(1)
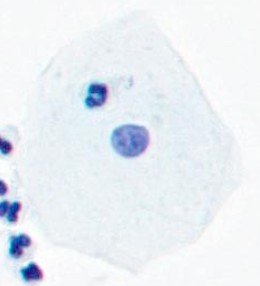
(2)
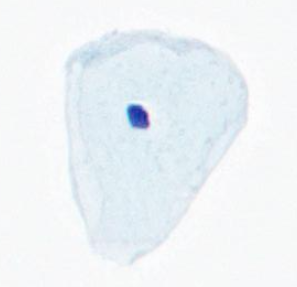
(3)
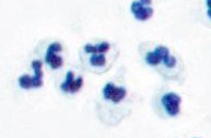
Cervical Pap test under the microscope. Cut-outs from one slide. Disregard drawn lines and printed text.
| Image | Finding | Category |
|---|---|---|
| 1 | intermediate squamous cell(s) | normal cellular component |
| 2 | superficial squamous cell(s) | normal cellular component |
| 3 | neutrophil(s) | - |